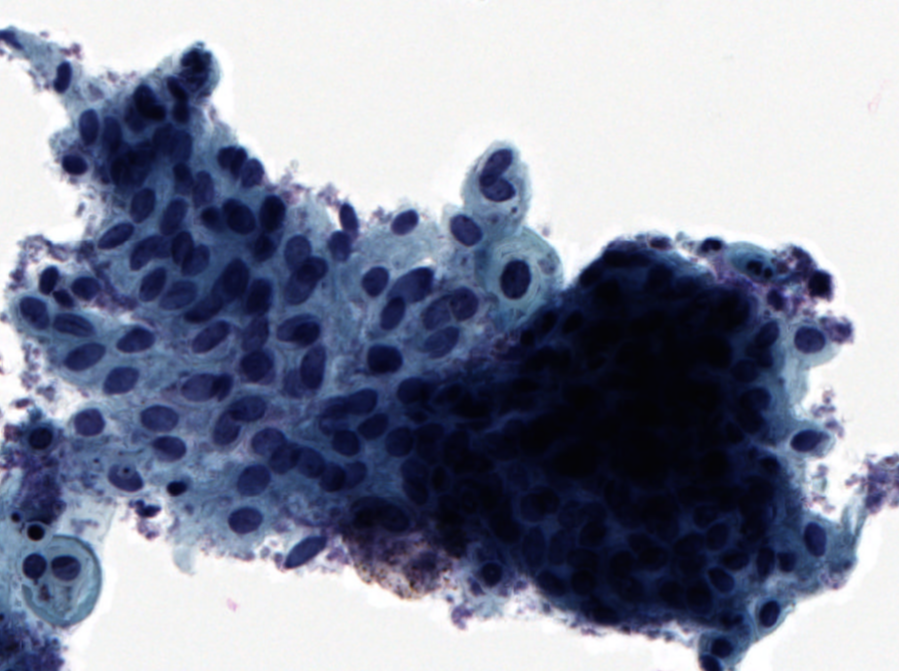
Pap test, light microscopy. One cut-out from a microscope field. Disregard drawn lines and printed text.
Interpretation: ASC-H.